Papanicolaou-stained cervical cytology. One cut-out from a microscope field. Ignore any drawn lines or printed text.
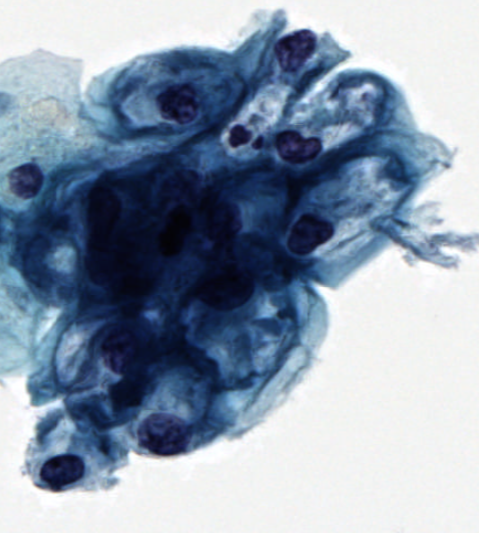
The finding here is LSIL.